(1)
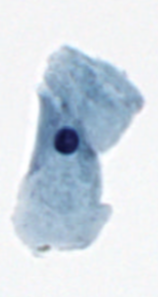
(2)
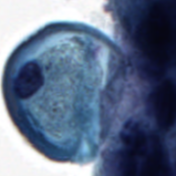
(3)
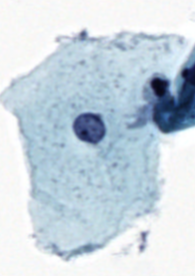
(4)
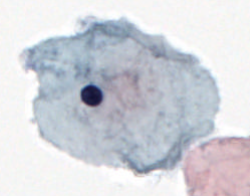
Papanicolaou-stained cervical cytology.
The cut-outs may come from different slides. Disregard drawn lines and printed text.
Image 1: intermediate squamous cell(s)
Image 2: ASC-US
Image 3: intermediate squamous cell(s)
Image 4: superficial squamous cell(s)